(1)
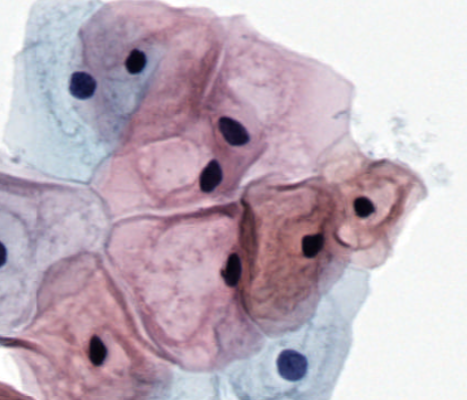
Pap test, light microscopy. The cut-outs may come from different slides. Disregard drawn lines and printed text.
Seen here: superficial squamous cell(s) (category: normal cellular component).
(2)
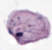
This shows superficial squamous cell(s).
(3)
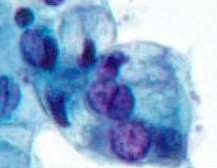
Seen here: endocervical glandular cell(s) (category: normal cellular component).
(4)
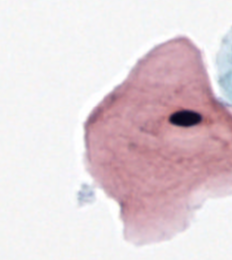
Superficial squamous cell(s). Category: normal cellular component.
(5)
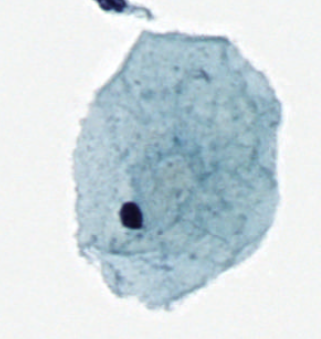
This shows intermediate squamous cell(s).